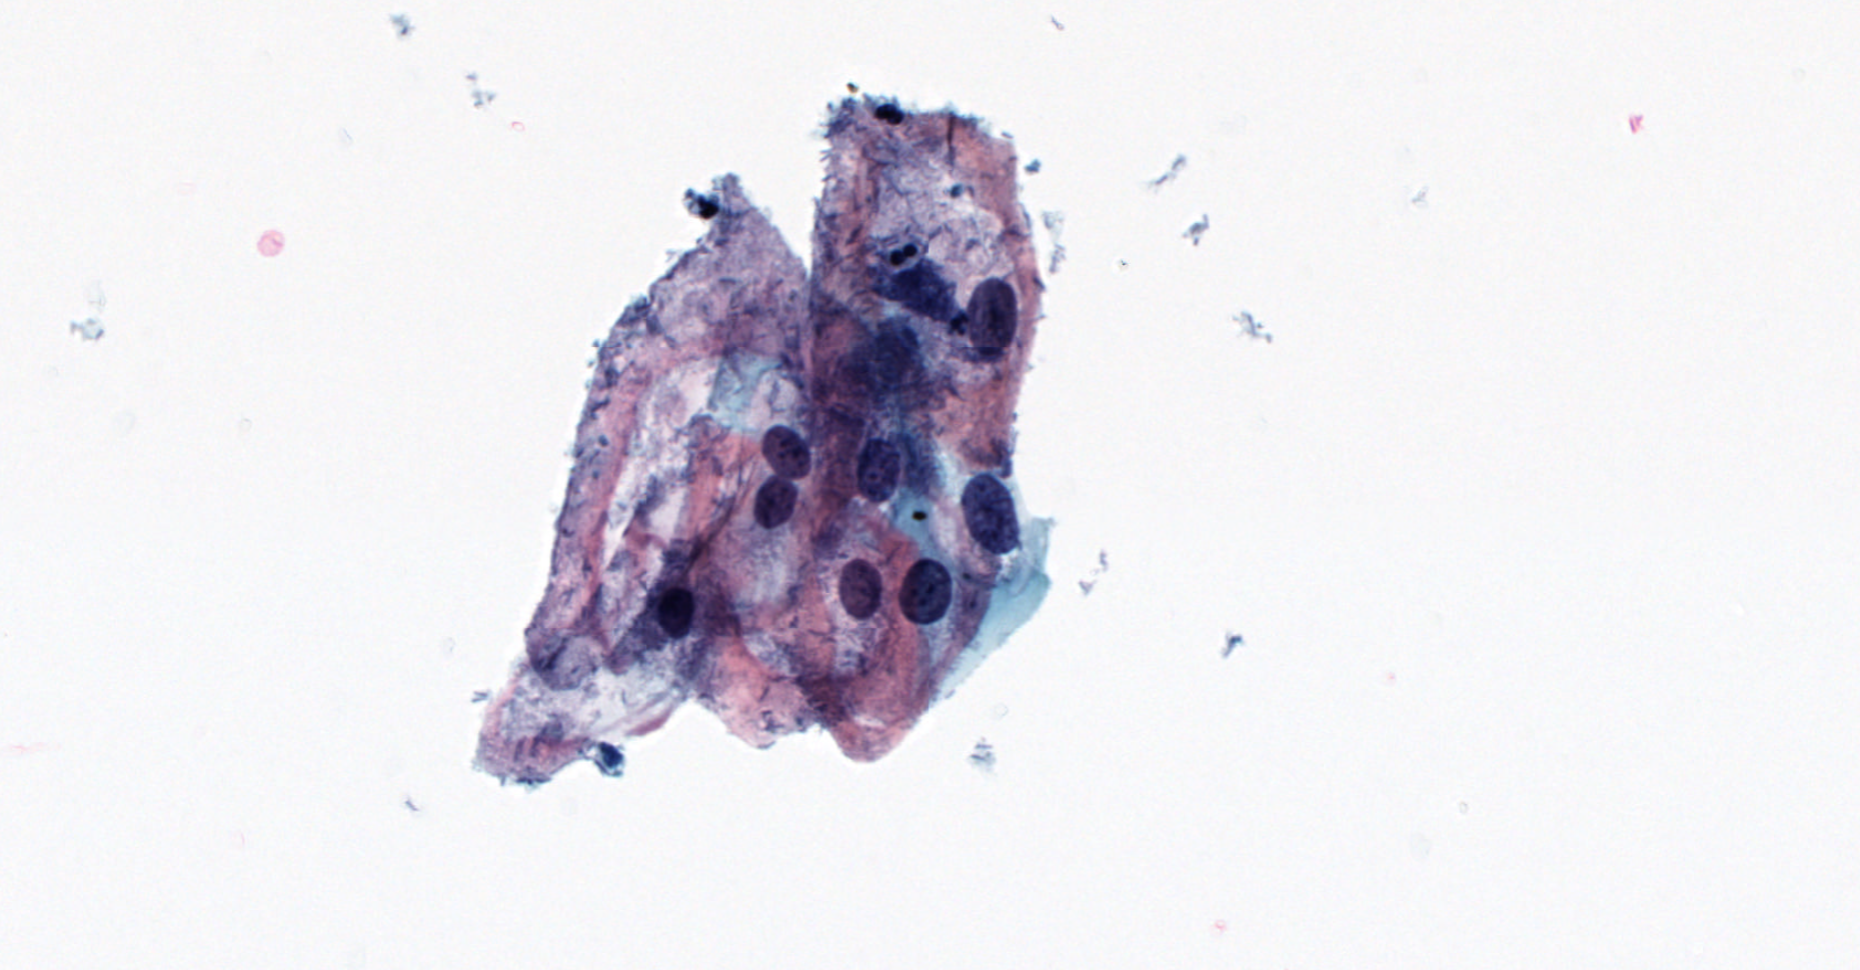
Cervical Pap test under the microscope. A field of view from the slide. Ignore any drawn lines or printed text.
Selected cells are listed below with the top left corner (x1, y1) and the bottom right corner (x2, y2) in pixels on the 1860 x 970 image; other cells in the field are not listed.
1. Low-grade squamous intraepithelial lesion (LSIL): x1=352, y1=21, x2=1259, y2=893